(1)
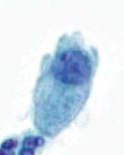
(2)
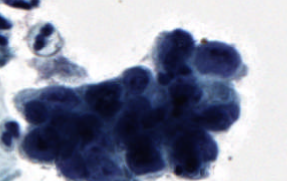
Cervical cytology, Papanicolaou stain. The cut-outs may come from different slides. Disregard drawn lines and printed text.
Image 1: endocervical cell(s)
Image 2: atypical endocervical cells, favor neoplastic